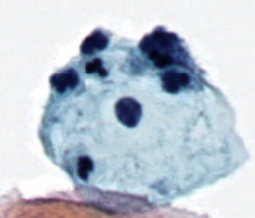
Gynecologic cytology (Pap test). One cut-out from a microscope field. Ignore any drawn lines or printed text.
Seen here: intermediate squamous cell(s) (category: normal cellular component).